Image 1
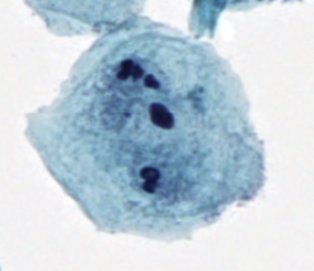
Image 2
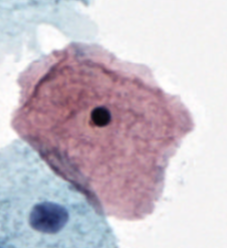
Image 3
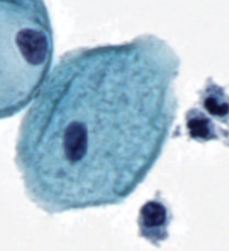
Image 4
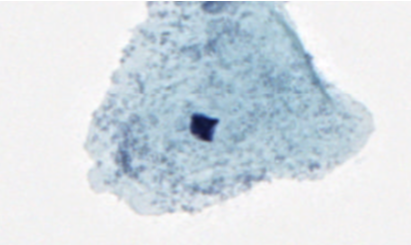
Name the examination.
Papanicolaou-stained cervical cytology.
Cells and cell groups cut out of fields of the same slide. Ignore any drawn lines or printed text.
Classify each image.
Image 1: superficial squamous cell(s)
Image 2: superficial squamous cell(s)
Image 3: intermediate squamous cell(s)
Image 4: superficial squamous cell(s)